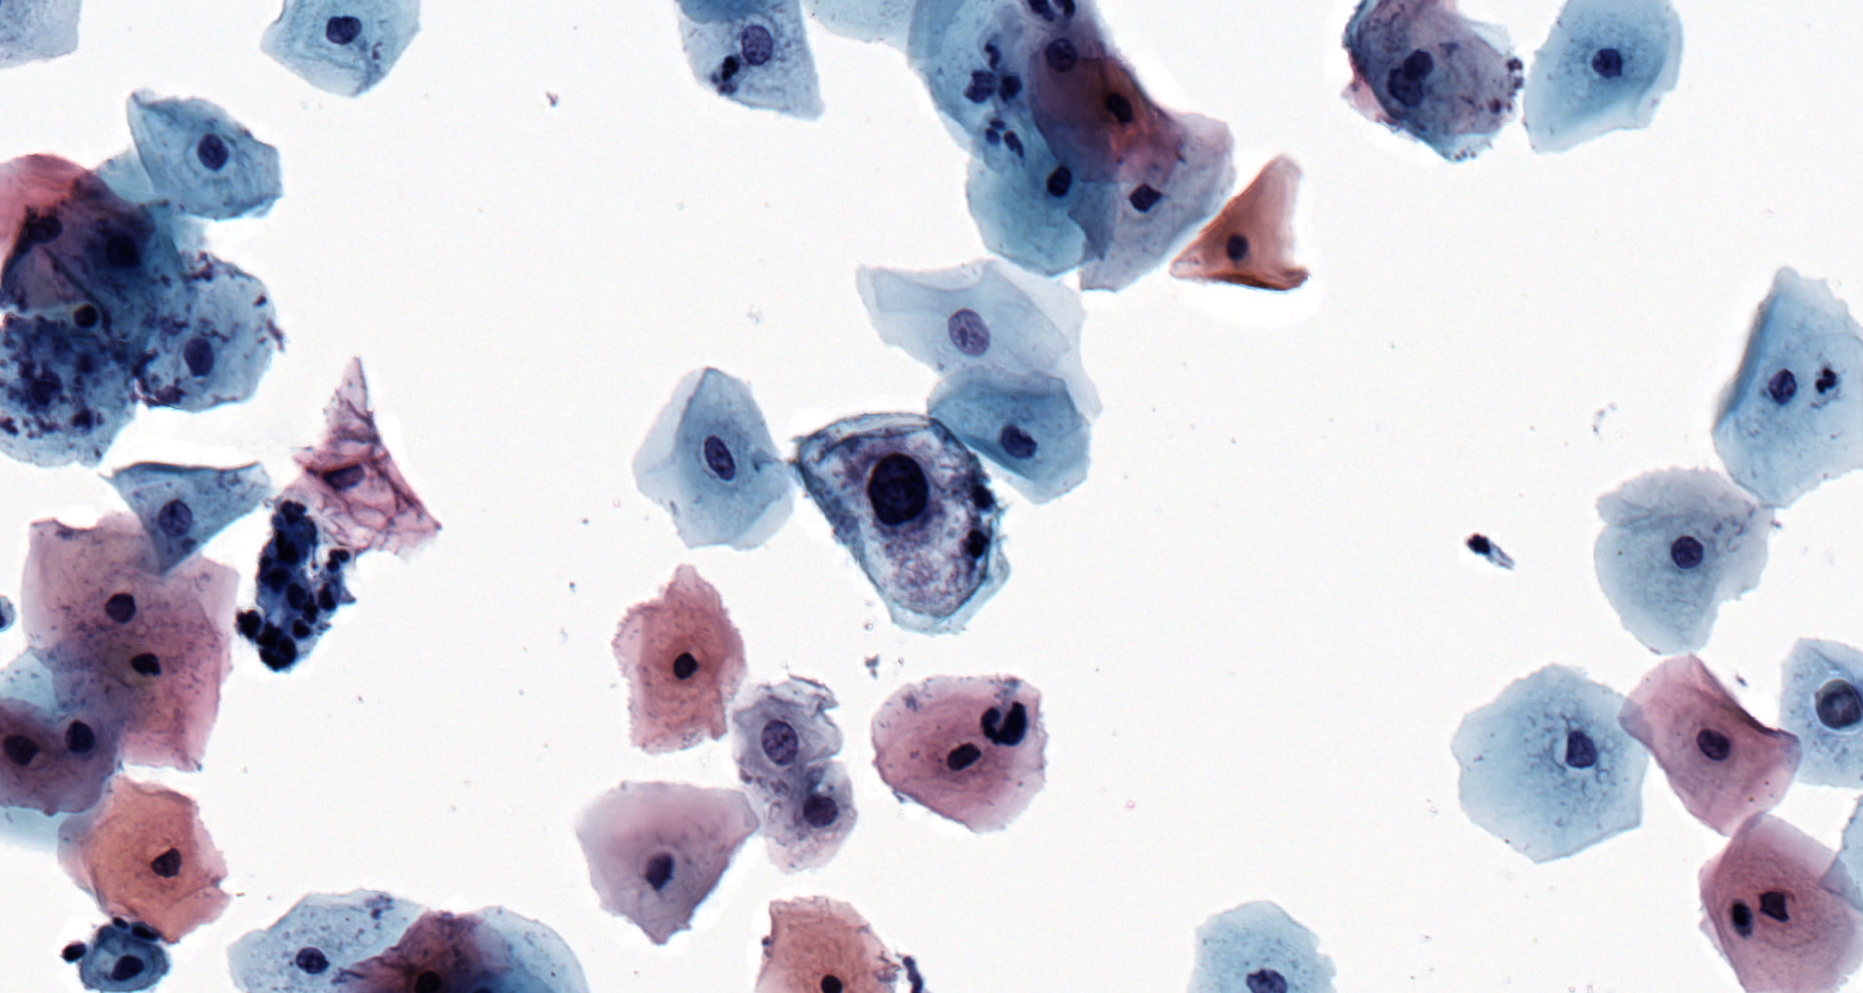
Pap test, light microscopy.
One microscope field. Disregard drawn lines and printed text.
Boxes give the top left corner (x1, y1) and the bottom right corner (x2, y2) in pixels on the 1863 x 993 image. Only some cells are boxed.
1. Superficial squamous cell(s): x1=58, y1=761, x2=251, y2=946
2. Superficial squamous cell(s): x1=545, y1=767, x2=785, y2=954
3. Superficial squamous cell(s): x1=584, y1=553, x2=765, y2=771
4. LSIL: x1=756, y1=401, x2=1042, y2=641
5. Superficial squamous cell(s): x1=835, y1=655, x2=1088, y2=846
6. Superficial squamous cell(s): x1=1152, y1=130, x2=1365, y2=309